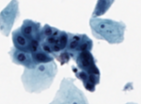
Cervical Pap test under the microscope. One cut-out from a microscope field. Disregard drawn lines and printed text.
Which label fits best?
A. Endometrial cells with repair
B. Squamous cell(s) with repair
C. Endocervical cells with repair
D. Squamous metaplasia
D. Squamous metaplasia